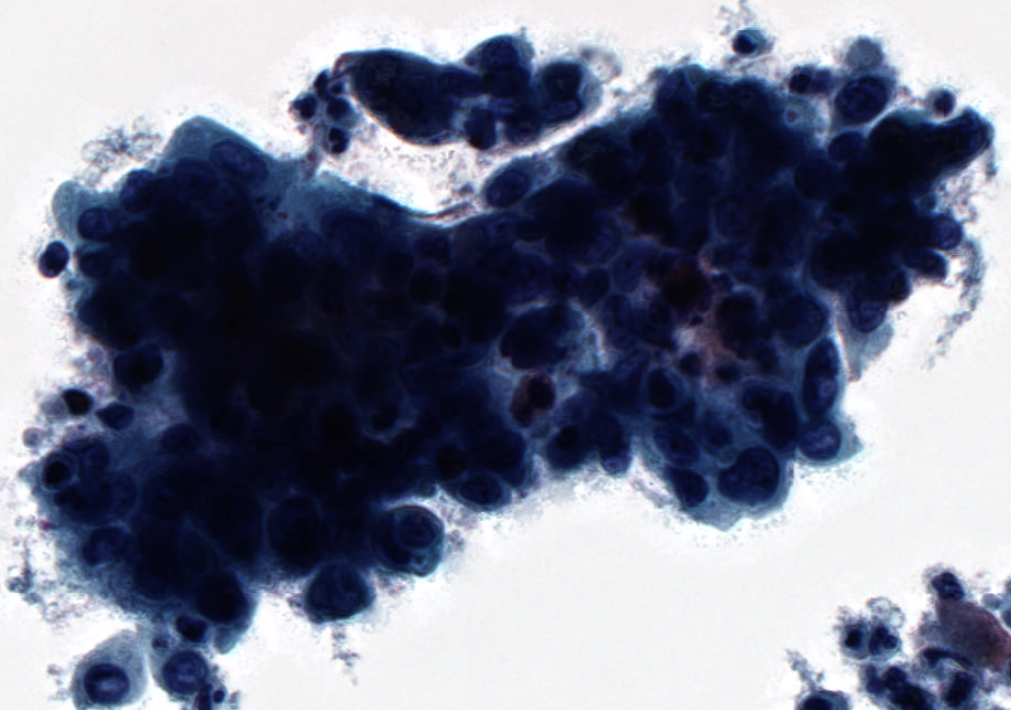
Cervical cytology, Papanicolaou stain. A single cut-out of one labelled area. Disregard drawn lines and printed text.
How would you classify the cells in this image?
ASC-H.